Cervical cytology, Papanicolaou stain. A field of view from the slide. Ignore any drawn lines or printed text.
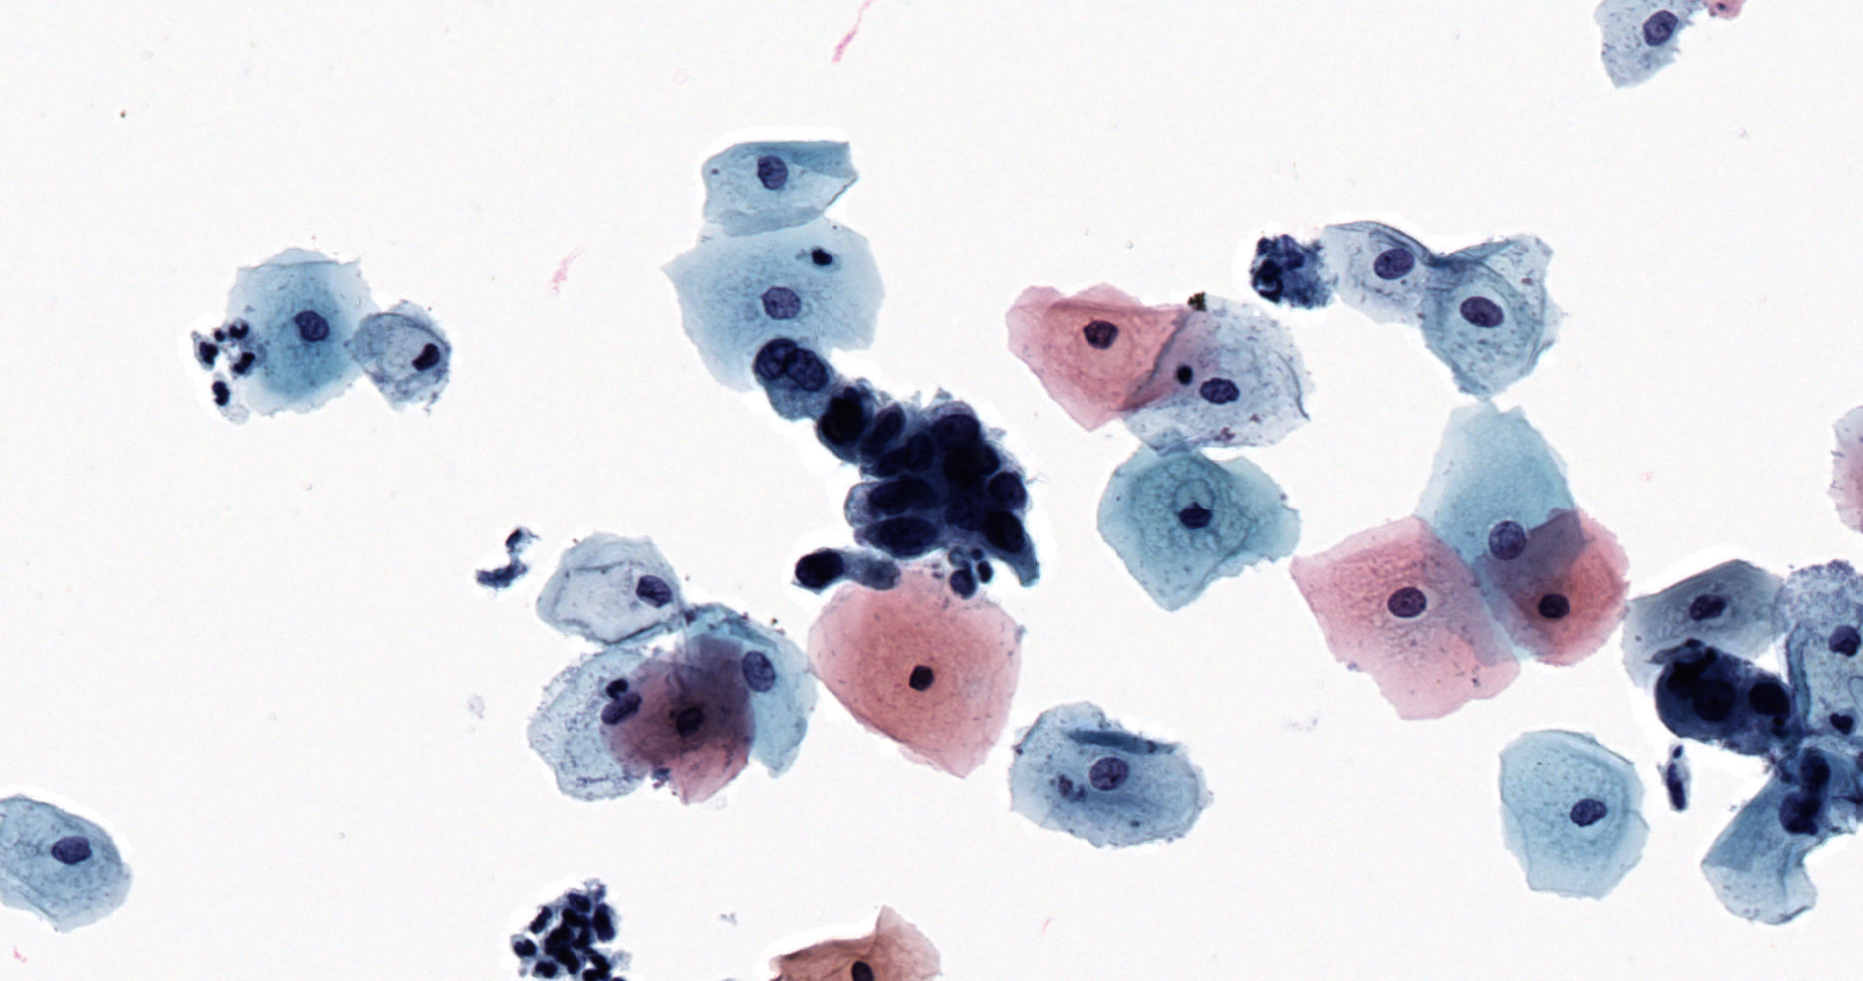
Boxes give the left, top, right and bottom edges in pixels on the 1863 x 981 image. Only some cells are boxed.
- left=721, top=311, right=1053, bottom=608: HSIL
- left=752, top=559, right=1086, bottom=791: superficial squamous cell(s)
- left=1296, top=197, right=1625, bottom=437: ASC-US